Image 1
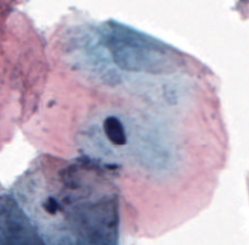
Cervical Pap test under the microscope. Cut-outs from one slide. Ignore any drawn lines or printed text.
{"finding": "superficial squamous cell(s)", "category": "normal cellular component"}
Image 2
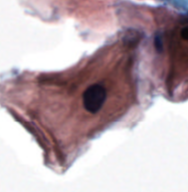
{"finding": "superficial squamous cell(s)", "category": "normal cellular component"}
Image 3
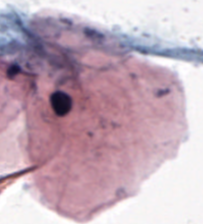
{"finding": "superficial squamous cell(s)", "category": "normal cellular component"}
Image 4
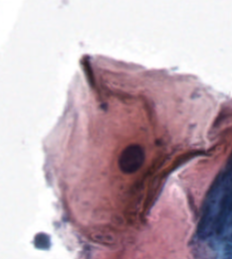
{"finding": "superficial squamous cell(s)", "category": "normal cellular component"}
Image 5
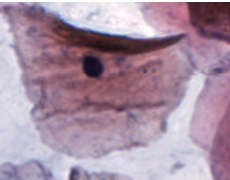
{"finding": "superficial squamous cell(s)", "category": "normal cellular component"}
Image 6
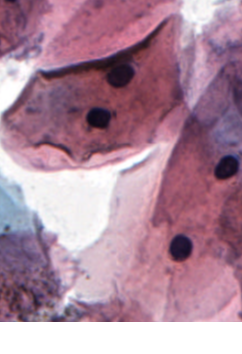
{"finding": "superficial squamous cell(s)", "category": "normal cellular component"}
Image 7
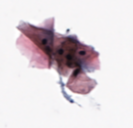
{"finding": "Candida spp.", "category": "organism"}
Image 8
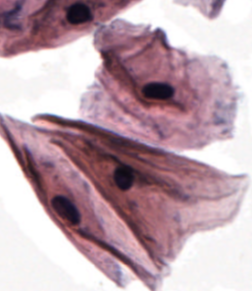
{"finding": "superficial squamous cell(s)", "category": "normal cellular component"}